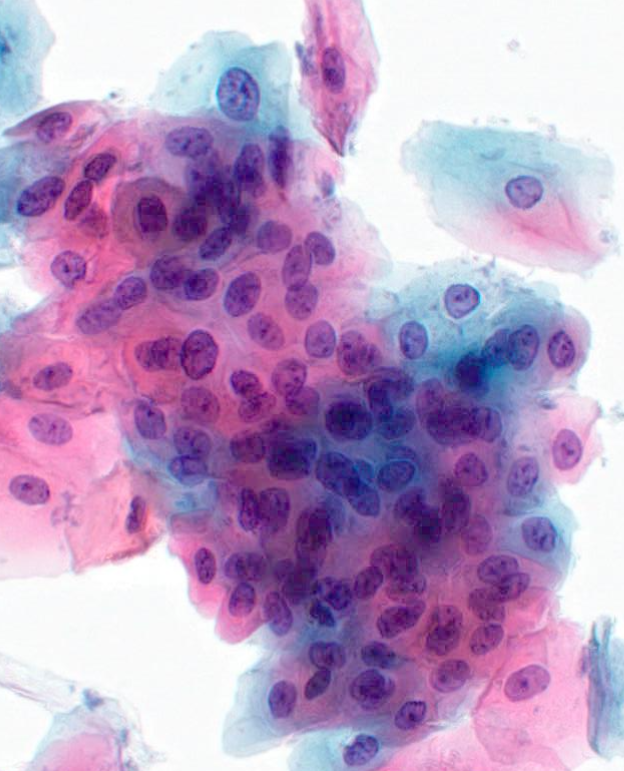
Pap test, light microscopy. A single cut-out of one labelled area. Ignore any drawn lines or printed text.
Atypical squamous cells of undetermined significance (ASC-US).